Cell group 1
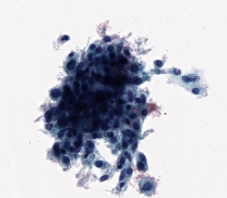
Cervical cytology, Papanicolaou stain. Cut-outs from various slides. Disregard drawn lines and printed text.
Seen here: squamous cell carcinoma (SCC) (category: epithelial cell abnormality, squamous).
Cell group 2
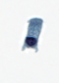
Read as endocervical glandular cell(s).
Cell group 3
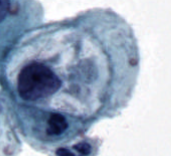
Read as low-grade squamous intraepithelial lesion (LSIL).
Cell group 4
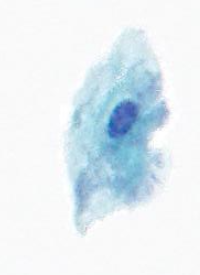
The finding here is intermediate squamous cell(s).
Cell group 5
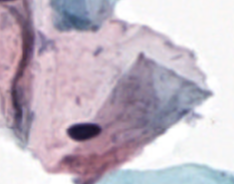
The finding here is superficial squamous cell(s).